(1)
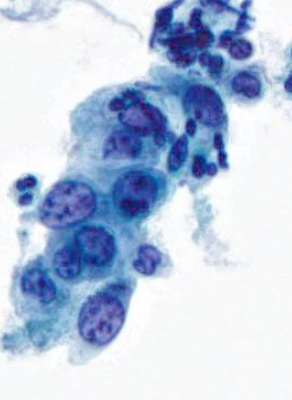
Cervical Pap test under the microscope.
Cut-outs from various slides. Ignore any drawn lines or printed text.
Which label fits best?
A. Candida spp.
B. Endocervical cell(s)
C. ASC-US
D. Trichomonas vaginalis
B. Endocervical cell(s)
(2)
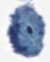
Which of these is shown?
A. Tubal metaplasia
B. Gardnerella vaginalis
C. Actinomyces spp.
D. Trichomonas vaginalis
B. Gardnerella vaginalis